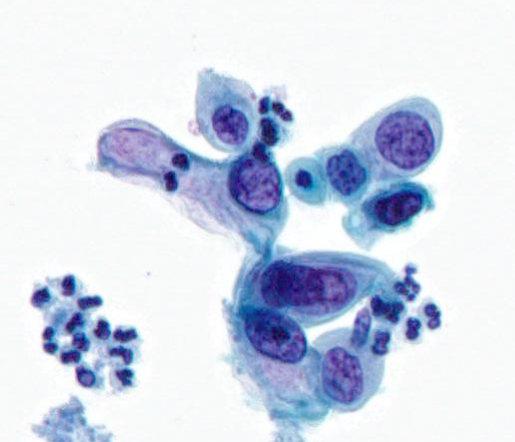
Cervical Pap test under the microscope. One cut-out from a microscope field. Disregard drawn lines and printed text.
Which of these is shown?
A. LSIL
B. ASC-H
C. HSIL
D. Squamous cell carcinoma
C. HSIL